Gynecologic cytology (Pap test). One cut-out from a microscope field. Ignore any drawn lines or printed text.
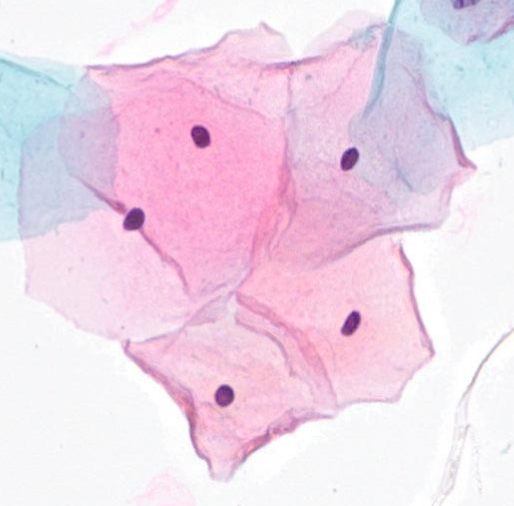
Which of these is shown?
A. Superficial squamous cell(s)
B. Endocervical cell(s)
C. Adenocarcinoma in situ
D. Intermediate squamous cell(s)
A. Superficial squamous cell(s)